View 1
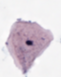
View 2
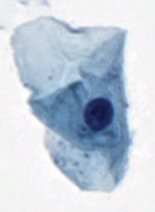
Papanicolaou-stained cervical cytology.
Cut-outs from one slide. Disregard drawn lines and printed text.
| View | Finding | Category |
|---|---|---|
| 1 | superficial squamous cell(s) | normal cellular component |
| 2 | intermediate squamous cell(s) | normal cellular component |